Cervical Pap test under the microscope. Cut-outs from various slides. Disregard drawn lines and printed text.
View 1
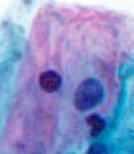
Seen here: superficial squamous cell(s) (category: normal cellular component).
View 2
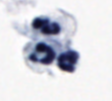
Interpretation: neutrophil(s).